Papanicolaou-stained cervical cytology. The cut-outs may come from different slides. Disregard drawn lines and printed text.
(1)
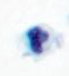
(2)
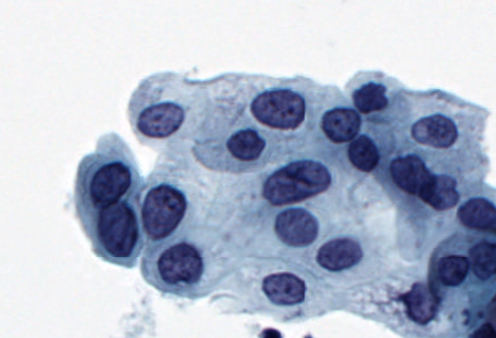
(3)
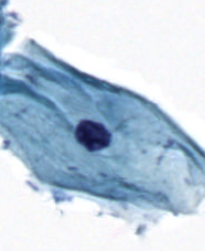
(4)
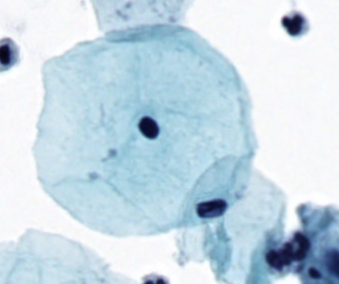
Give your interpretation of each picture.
Image 1: neutrophil(s)
Image 2: high-grade squamous intraepithelial lesion (HSIL)
Image 3: intermediate squamous cell(s)
Image 4: superficial squamous cell(s)